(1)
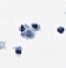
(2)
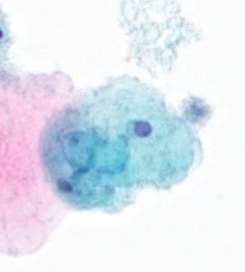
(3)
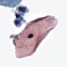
Cervical cytology, Papanicolaou stain.
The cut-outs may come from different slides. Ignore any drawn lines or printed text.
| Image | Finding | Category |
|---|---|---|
| 1 | Trichomonas vaginalis | organism |
| 2 | Trichomonas vaginalis | organism |
| 3 | superficial squamous cell(s) | normal cellular component |